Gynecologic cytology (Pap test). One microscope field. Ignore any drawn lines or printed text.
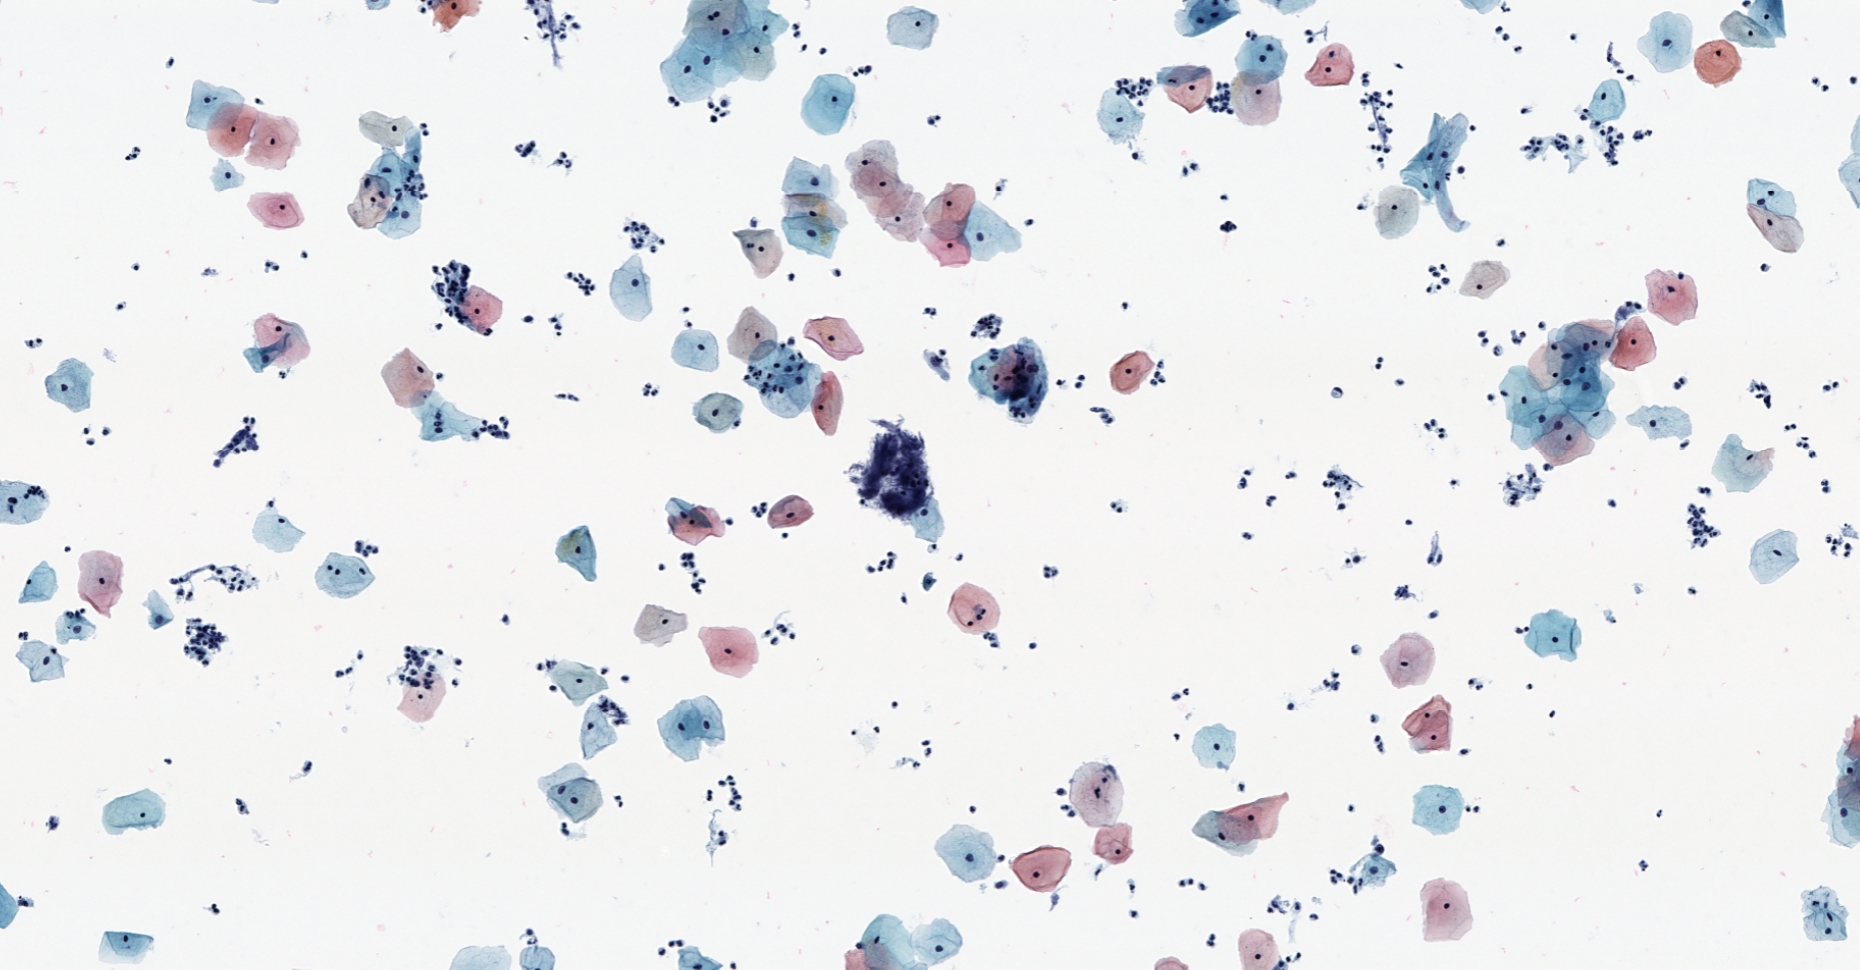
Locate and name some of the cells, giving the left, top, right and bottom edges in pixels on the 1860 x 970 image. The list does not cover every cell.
1. Actinomyces spp.: left=841, top=412, right=953, bottom=530